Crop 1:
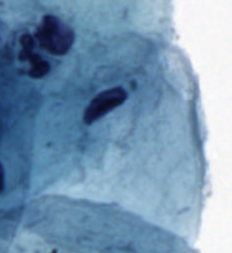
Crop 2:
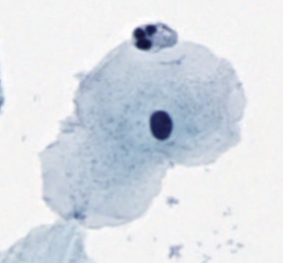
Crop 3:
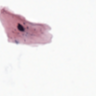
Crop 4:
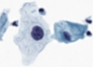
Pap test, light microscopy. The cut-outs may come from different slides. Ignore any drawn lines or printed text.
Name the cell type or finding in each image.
Crop 1: superficial squamous cell(s)
Crop 2: superficial squamous cell(s)
Crop 3: superficial squamous cell(s)
Crop 4: low-grade squamous intraepithelial lesion (LSIL)